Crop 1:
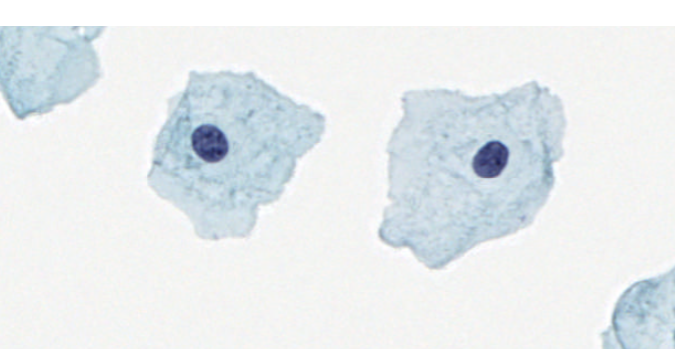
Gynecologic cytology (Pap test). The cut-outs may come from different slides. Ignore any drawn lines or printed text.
{"finding": "intermediate squamous cell(s)", "category": "normal cellular component"}
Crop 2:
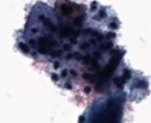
{"finding": "Gardnerella vaginalis", "category": "organism"}
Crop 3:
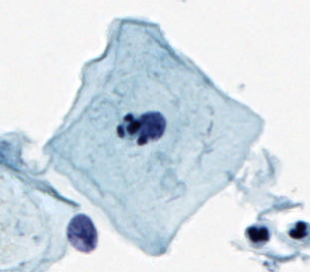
{"finding": "intermediate squamous cell(s)", "category": "normal cellular component"}
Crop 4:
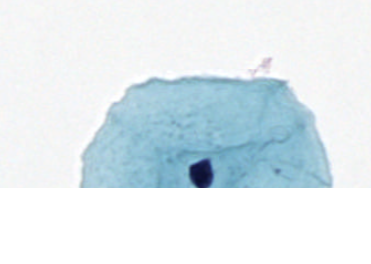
{"finding": "superficial squamous cell(s)", "category": "normal cellular component"}